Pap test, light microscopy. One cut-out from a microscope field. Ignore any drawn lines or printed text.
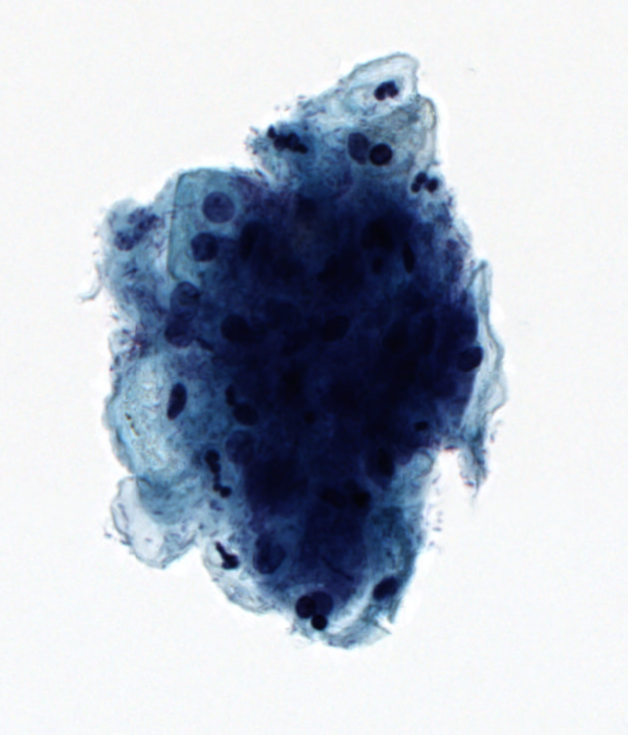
This shows ASC-US.